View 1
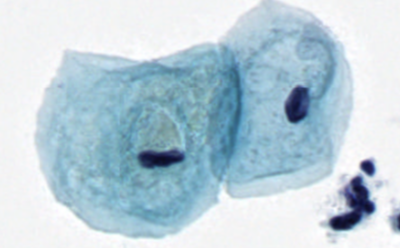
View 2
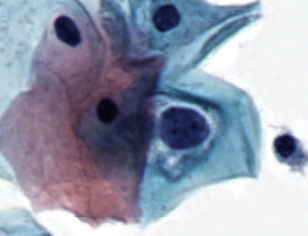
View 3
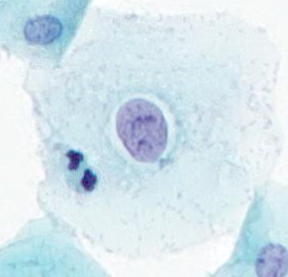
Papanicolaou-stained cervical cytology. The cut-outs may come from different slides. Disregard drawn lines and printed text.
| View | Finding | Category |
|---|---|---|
| 1 | superficial squamous cell(s) | normal cellular component |
| 2 | low-grade squamous intraepithelial lesion (LSIL) | epithelial cell abnormality, squamous |
| 3 | intermediate squamous cell(s) | normal cellular component |